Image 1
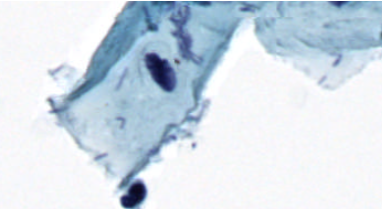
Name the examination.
Papanicolaou-stained cervical cytology.
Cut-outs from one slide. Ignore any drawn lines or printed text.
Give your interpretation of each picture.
Seen here: superficial squamous cell(s) (category: normal cellular component).
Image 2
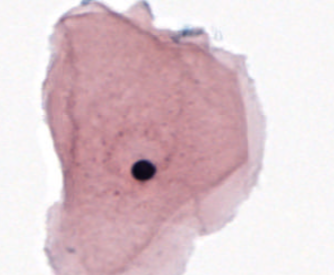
Seen here: superficial squamous cell(s) (category: normal cellular component).
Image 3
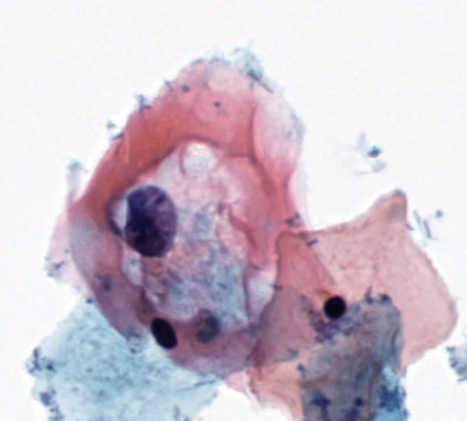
The finding here is LSIL.
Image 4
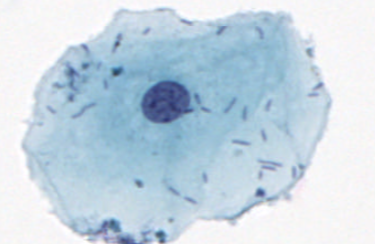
Intermediate squamous cell(s). Category: normal cellular component.
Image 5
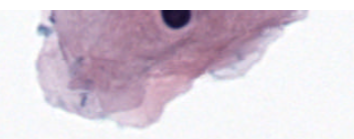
Interpretation: superficial squamous cell(s).
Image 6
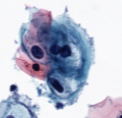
Seen here: LSIL (category: epithelial cell abnormality, squamous).